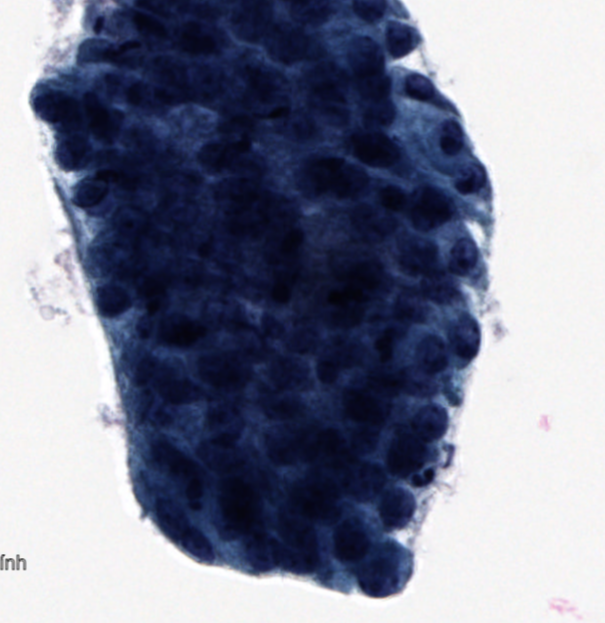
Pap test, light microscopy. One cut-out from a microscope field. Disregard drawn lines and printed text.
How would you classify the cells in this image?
Endocervical cell(s).